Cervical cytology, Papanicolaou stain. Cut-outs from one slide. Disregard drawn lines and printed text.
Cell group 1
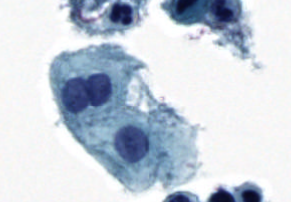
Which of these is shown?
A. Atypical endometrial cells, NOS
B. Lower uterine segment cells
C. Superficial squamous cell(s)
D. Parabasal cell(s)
D. Parabasal cell(s)
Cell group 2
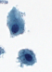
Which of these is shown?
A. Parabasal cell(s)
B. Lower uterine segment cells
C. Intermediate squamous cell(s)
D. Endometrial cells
A. Parabasal cell(s)